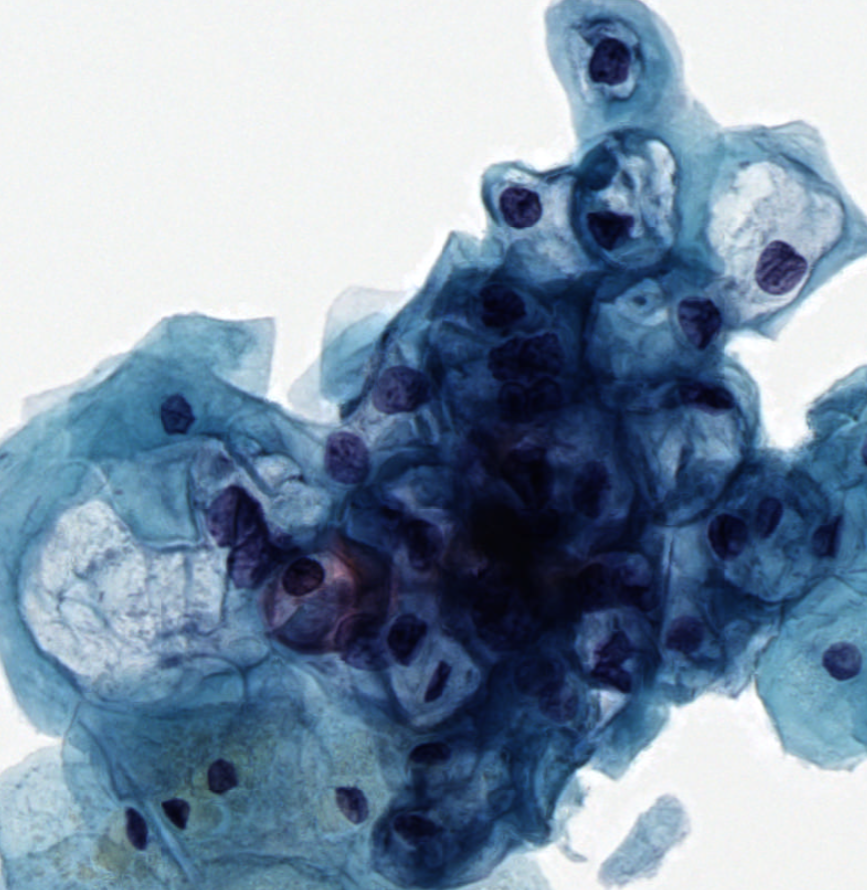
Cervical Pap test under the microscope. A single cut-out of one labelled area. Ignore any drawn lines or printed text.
Finding: low-grade squamous intraepithelial lesion (LSIL)
Category: epithelial cell abnormality, squamous